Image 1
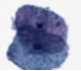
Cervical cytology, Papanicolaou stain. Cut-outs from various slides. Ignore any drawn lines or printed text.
The finding here is shift in flora suggestive of bacterial vaginosis.
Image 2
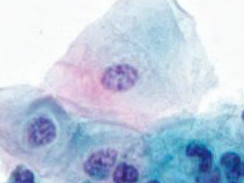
Interpretation: intermediate squamous cell(s).
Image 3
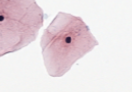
Read as superficial squamous cell(s).
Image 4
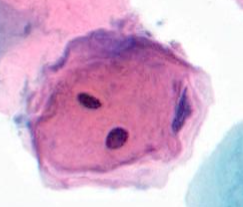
Seen here: superficial squamous cell(s) (category: normal cellular component).